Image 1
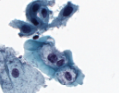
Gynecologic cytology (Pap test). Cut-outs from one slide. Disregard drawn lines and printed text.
{"finding": "LSIL", "category": "epithelial cell abnormality, squamous"}
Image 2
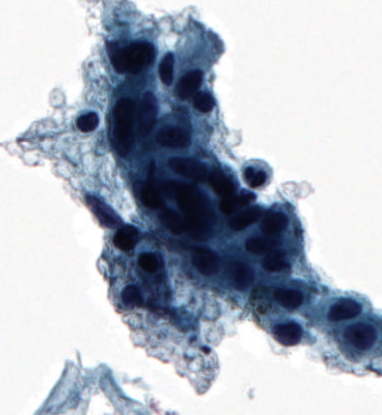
{"finding": "HSIL", "category": "epithelial cell abnormality, squamous"}
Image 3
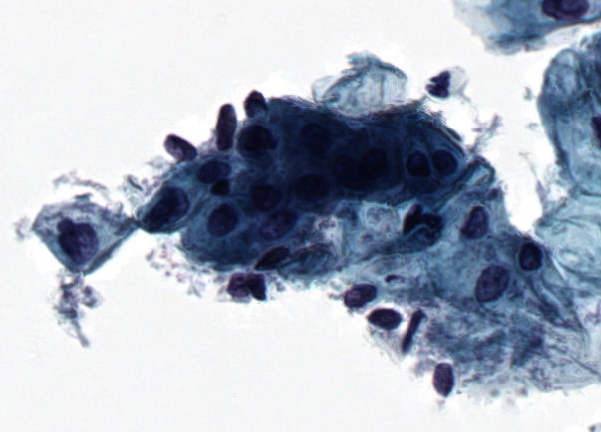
{"finding": "LSIL", "category": "epithelial cell abnormality, squamous"}